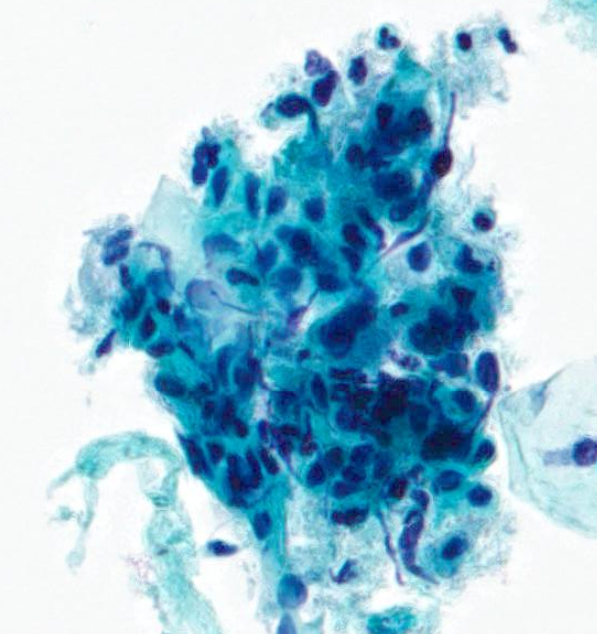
Cervical Pap test under the microscope.
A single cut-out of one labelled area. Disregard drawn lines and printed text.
Read as squamous metaplasia.